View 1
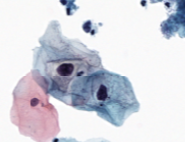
Cervical Pap test under the microscope.
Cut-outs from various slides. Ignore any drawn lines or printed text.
Finding: low-grade squamous intraepithelial lesion (LSIL)
Category: epithelial cell abnormality, squamous
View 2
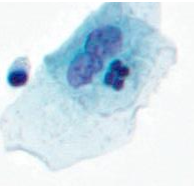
Finding: intermediate squamous cell(s)
Category: normal cellular component
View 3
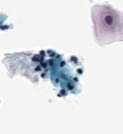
Finding: polymorphonuclear neutrophil(s)
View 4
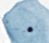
Finding: superficial squamous cell(s)
Category: normal cellular component
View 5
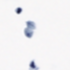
Finding: Trichomonas vaginalis
Category: organism
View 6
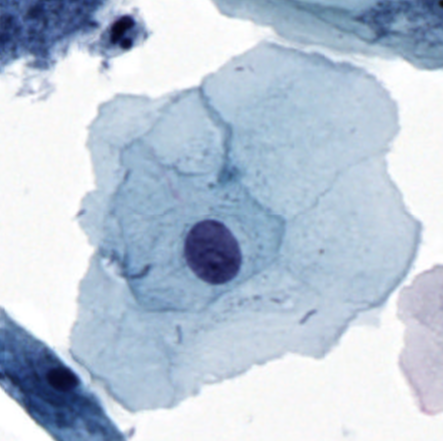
Finding: intermediate squamous cell(s)
Category: normal cellular component
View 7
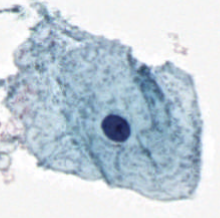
Finding: intermediate squamous cell(s)
Category: normal cellular component
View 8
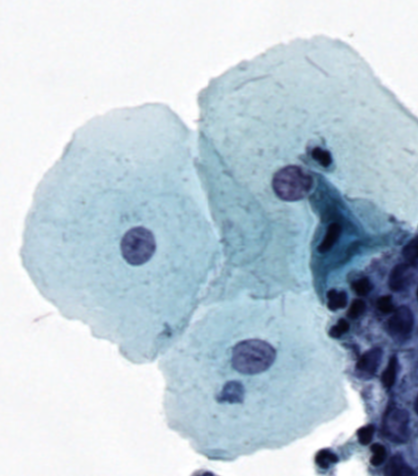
Finding: intermediate squamous cell(s)
Category: normal cellular component